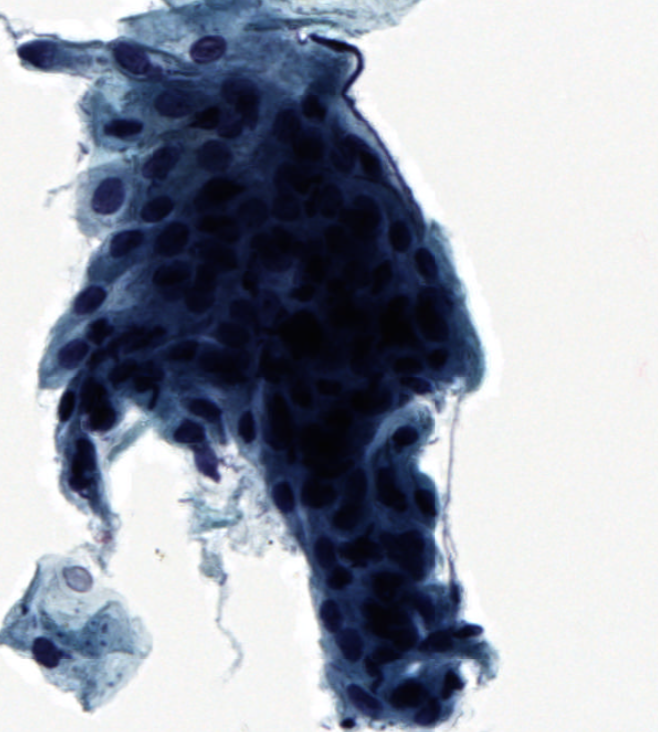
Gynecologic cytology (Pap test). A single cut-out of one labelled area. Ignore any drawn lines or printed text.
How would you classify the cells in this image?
This shows squamous metaplasia.